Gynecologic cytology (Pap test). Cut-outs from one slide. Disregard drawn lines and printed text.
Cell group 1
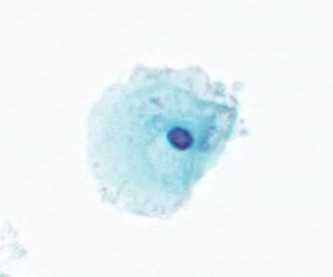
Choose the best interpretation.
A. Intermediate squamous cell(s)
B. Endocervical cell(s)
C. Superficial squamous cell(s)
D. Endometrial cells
A. Intermediate squamous cell(s)
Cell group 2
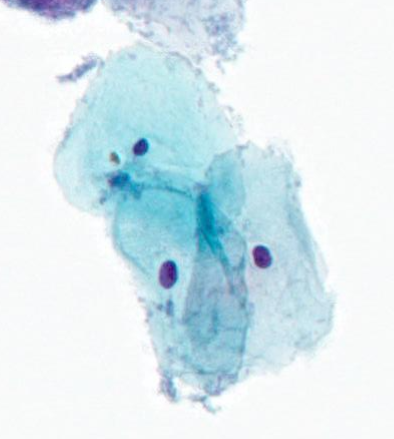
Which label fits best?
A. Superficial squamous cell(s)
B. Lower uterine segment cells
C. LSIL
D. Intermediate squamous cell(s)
A. Superficial squamous cell(s)
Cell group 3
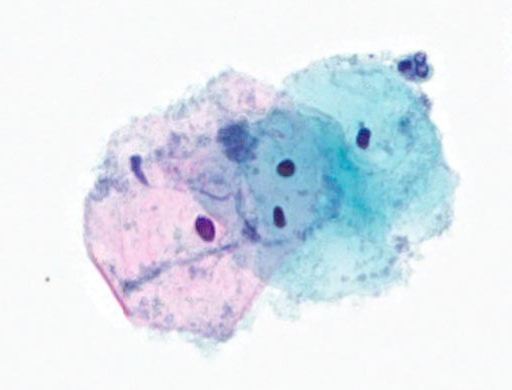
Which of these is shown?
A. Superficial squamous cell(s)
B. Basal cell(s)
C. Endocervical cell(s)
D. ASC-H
A. Superficial squamous cell(s)